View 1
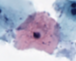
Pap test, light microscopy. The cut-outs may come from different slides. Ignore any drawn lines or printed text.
Finding: superficial squamous cell(s)
Category: normal cellular component
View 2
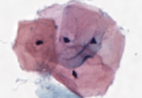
Finding: superficial squamous cell(s)
Category: normal cellular component
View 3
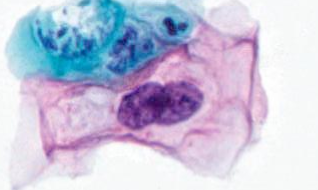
Finding: LSIL
Category: epithelial cell abnormality, squamous
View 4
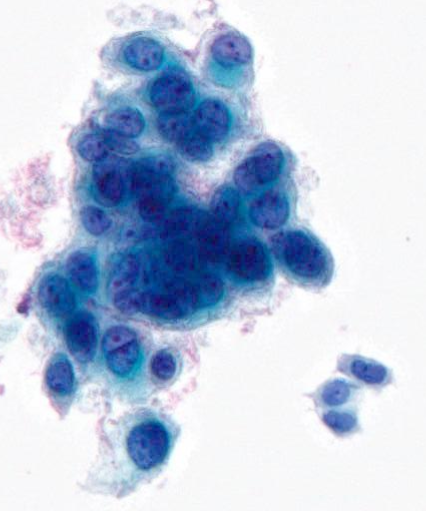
Finding: HSIL
Category: epithelial cell abnormality, squamous
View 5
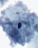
Finding: shift in flora suggestive of bacterial vaginosis
Category: organism
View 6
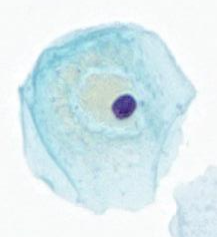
Finding: superficial squamous cell(s)
Category: normal cellular component